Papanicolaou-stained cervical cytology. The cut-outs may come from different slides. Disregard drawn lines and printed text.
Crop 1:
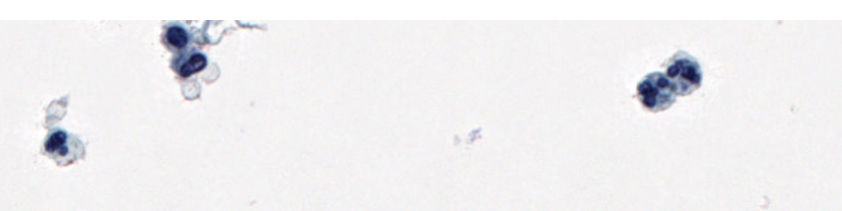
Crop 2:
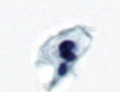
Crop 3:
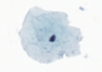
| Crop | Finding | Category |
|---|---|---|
| 1 | neutrophil(s) | - |
| 2 | neutrophil(s) | - |
| 3 | superficial squamous cell(s) | normal cellular component |